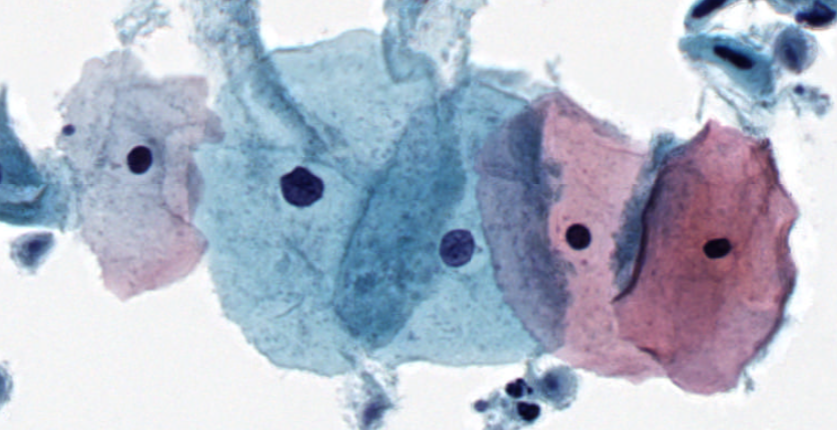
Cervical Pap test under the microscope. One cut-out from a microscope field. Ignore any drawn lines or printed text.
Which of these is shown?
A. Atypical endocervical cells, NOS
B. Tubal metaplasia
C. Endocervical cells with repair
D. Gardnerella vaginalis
D. Gardnerella vaginalis